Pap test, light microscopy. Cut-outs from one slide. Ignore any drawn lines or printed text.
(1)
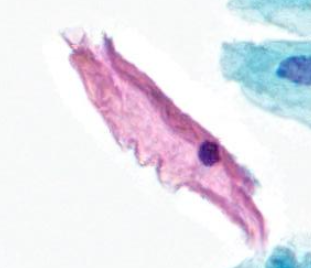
Seen here: superficial squamous cell(s) (category: normal cellular component).
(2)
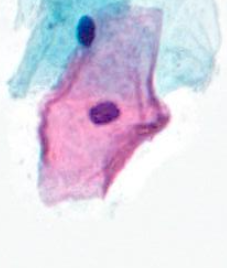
Read as atypical squamous cells of undetermined significance (ASC-US).
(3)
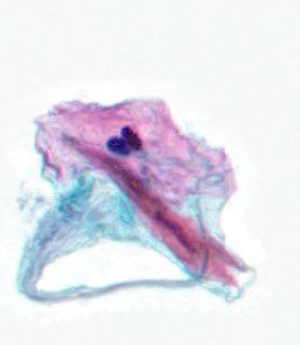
Interpretation: superficial squamous cell(s).
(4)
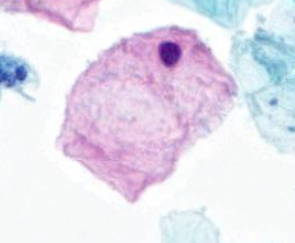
Read as superficial squamous cell(s).
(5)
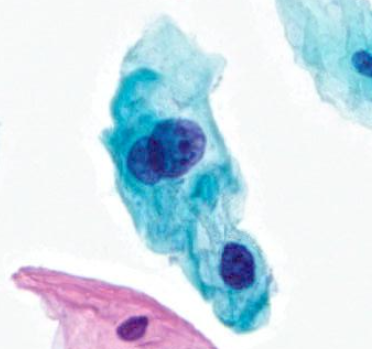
The finding here is LSIL.